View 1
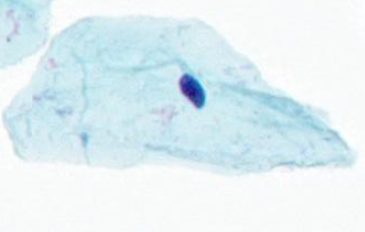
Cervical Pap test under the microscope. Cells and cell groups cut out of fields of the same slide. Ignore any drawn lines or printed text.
{"finding": "superficial squamous cell(s)", "category": "normal cellular component"}
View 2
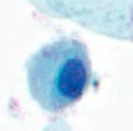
{"finding": "squamous metaplasia", "category": "non-neoplastic finding"}
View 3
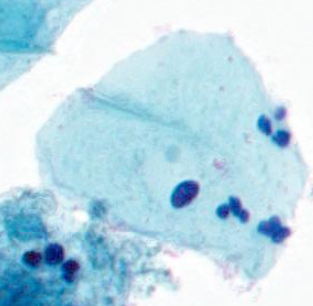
{"finding": "superficial squamous cell(s)", "category": "normal cellular component"}
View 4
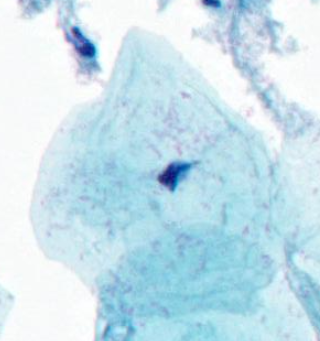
{"finding": "superficial squamous cell(s)", "category": "normal cellular component"}